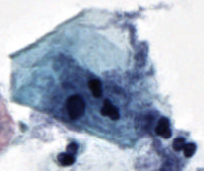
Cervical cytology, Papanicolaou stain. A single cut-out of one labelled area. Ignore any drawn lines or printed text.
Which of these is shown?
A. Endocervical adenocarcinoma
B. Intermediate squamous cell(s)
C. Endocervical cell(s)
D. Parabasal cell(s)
B. Intermediate squamous cell(s)